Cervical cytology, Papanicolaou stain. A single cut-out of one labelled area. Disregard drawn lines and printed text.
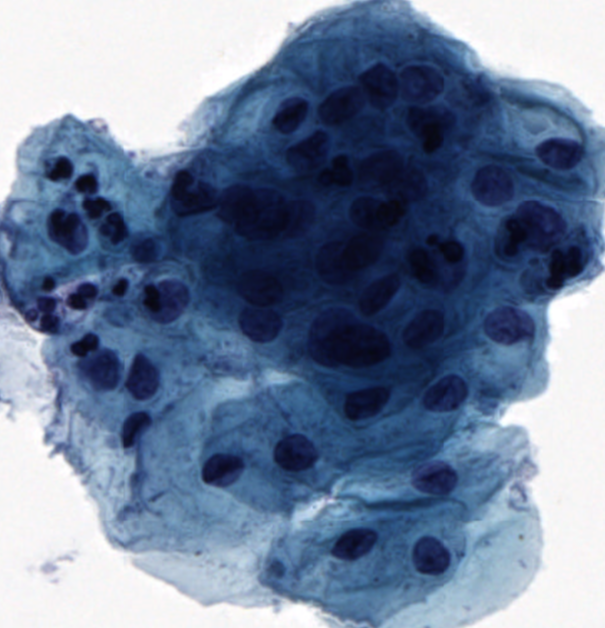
Finding: intermediate squamous cell(s)
Category: normal cellular component